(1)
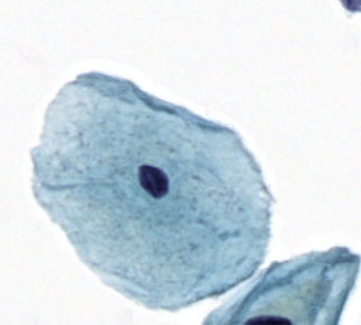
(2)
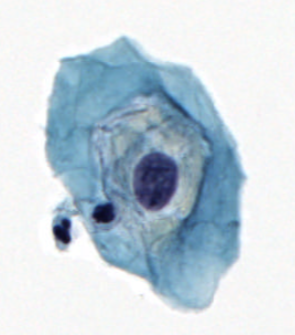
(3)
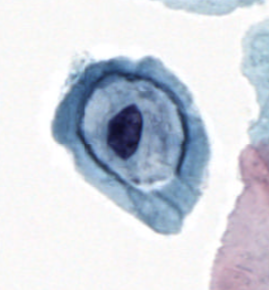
Cervical Pap test under the microscope.
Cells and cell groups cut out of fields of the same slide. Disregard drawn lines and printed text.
Image 1: superficial squamous cell(s)
Image 2: atypical squamous cells of undetermined significance (ASC-US)
Image 3: LSIL